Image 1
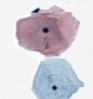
Cervical cytology, Papanicolaou stain.
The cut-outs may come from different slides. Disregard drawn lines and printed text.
Finding: superficial squamous cell(s)
Category: normal cellular component
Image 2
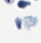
Finding: Trichomonas vaginalis
Category: organism
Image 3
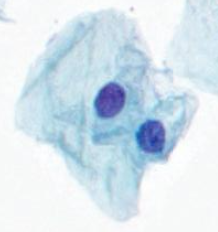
Finding: intermediate squamous cell(s)
Category: normal cellular component
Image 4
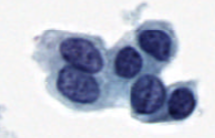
Finding: HSIL
Category: epithelial cell abnormality, squamous
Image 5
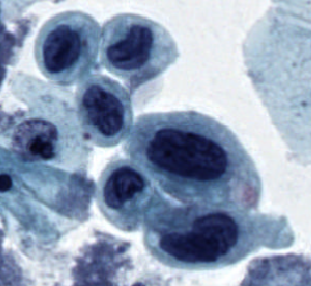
Finding: HSIL
Category: epithelial cell abnormality, squamous
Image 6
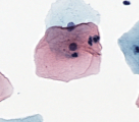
Finding: superficial squamous cell(s)
Category: normal cellular component
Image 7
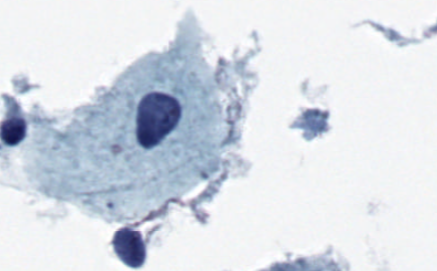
Finding: ASC-US
Category: epithelial cell abnormality, squamous
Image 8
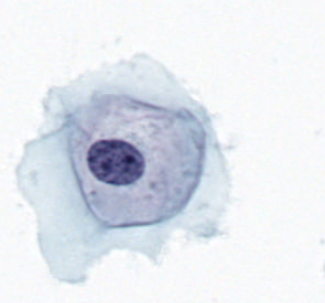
Finding: ASC-US
Category: epithelial cell abnormality, squamous